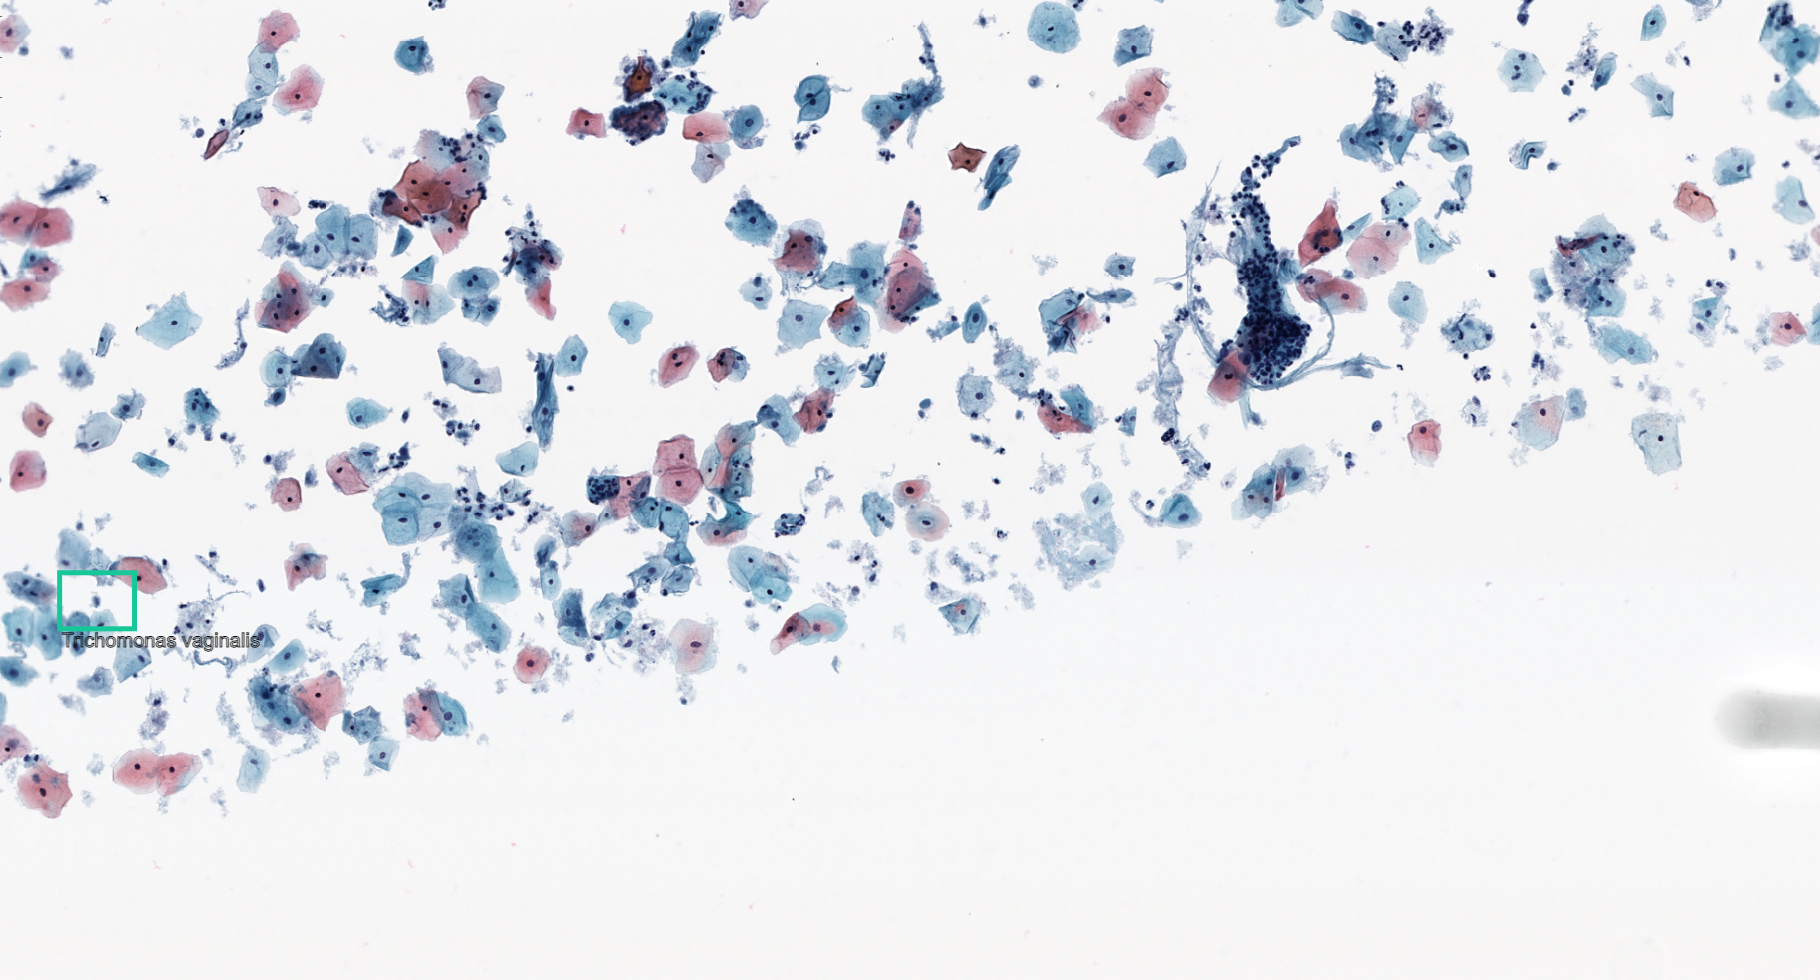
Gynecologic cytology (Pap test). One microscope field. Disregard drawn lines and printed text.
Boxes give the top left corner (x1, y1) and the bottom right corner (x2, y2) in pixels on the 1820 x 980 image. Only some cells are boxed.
- x1=60, y1=573, x2=135, y2=629: Trichomonas vaginalis
- x1=412, y1=396, x2=515, y2=472: Trichomonas vaginalis
- x1=710, y1=567, x2=789, y2=637: Trichomonas vaginalis
- x1=926, y1=394, x2=1043, y2=489: Trichomonas vaginalis
- x1=1131, y1=252, x2=1222, y2=321: Trichomonas vaginalis
- x1=1425, y1=292, x2=1510, y2=358: Trichomonas vaginalis
- x1=1523, y1=55, x2=1611, y2=128: Trichomonas vaginalis
- x1=1696, y1=217, x2=1771, y2=292: Trichomonas vaginalis